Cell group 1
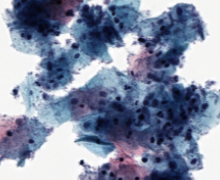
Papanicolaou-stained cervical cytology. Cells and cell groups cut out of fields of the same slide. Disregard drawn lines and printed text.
Read as shift in flora suggestive of bacterial vaginosis.
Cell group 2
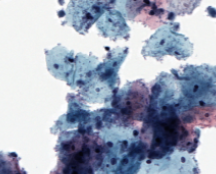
This shows shift in flora suggestive of bacterial vaginosis.
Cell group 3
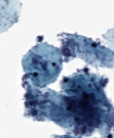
Shift in flora suggestive of bacterial vaginosis. Category: organism.
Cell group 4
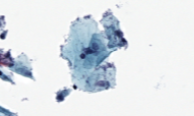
This shows shift in flora suggestive of bacterial vaginosis.
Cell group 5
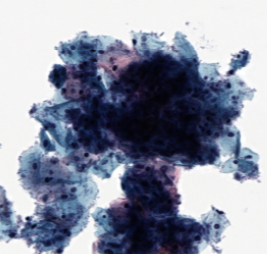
Shift in flora suggestive of bacterial vaginosis. Category: organism.